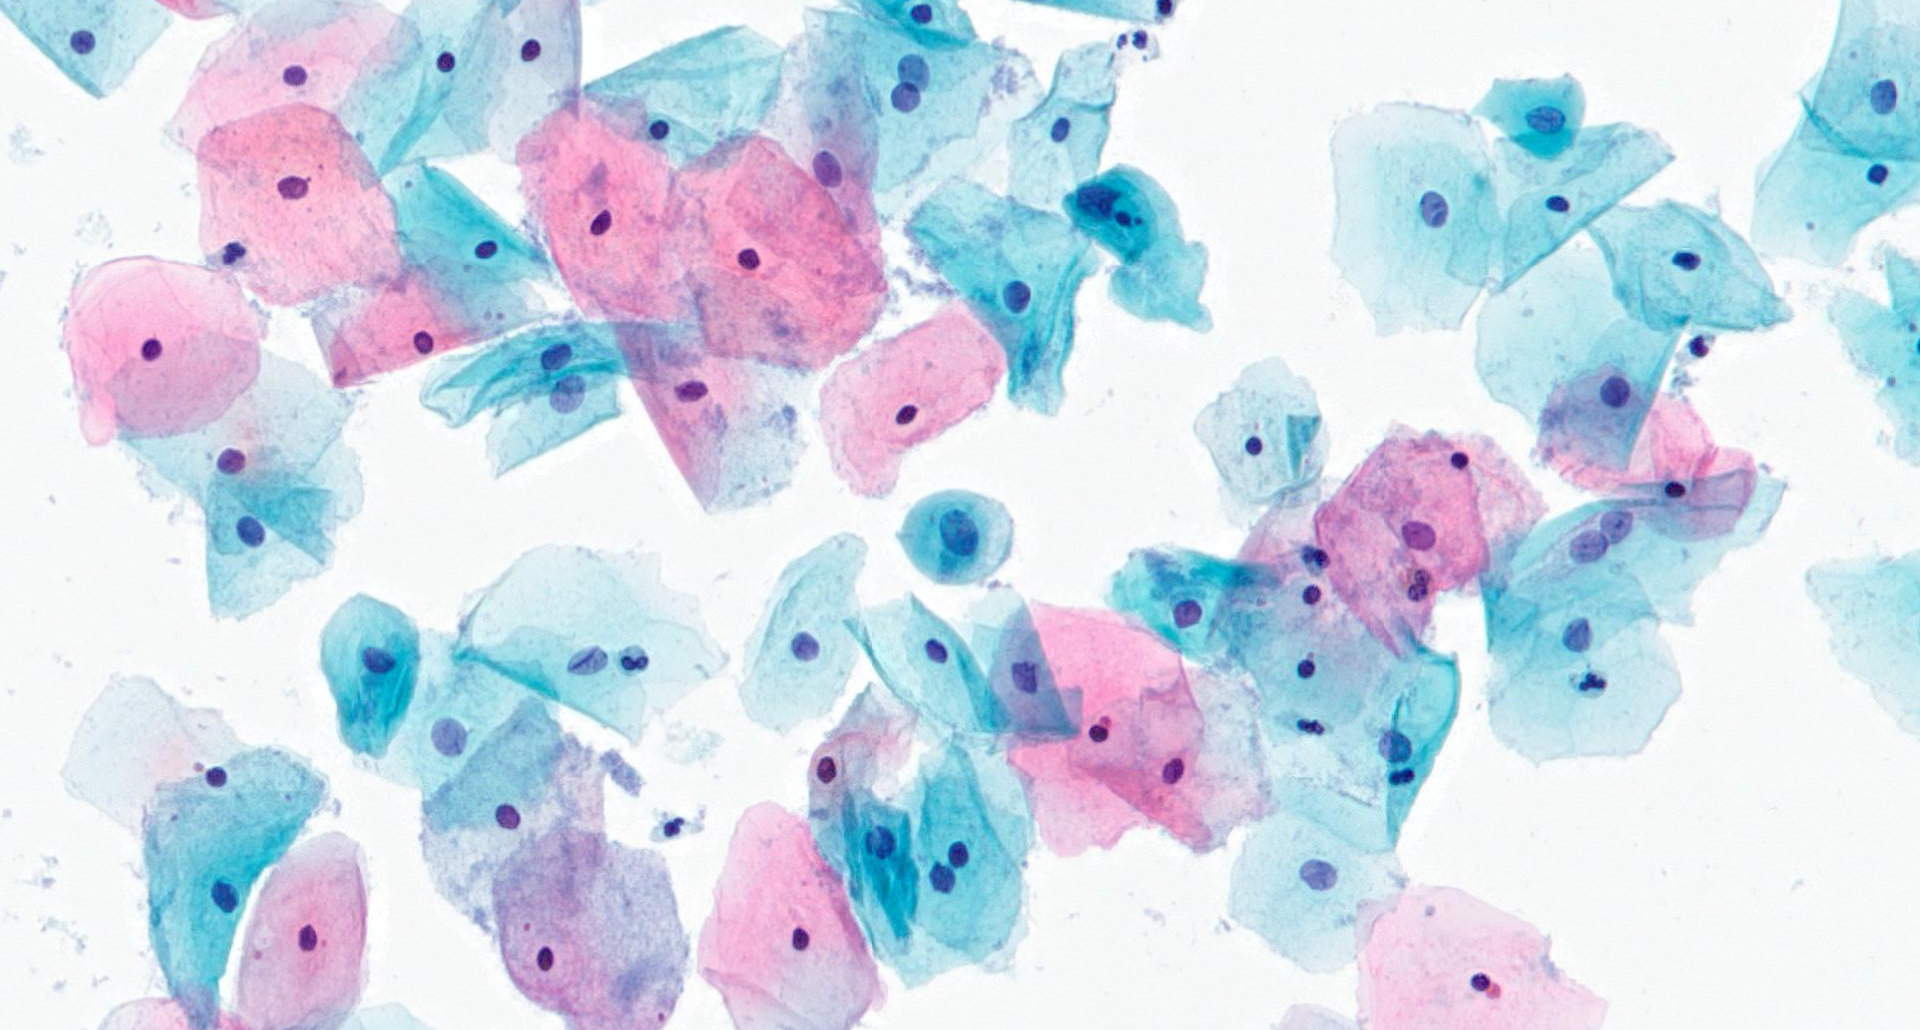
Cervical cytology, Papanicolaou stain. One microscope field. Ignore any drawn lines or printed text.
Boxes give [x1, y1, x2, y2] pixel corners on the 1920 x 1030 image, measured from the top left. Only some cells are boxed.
- [300, 534, 731, 812]: intermediate squamous cell(s)
- [410, 315, 645, 473]: intermediate squamous cell(s)
- [742, 494, 1121, 997]: intermediate squamous cell(s)
- [1225, 776, 1414, 976]: intermediate squamous cell(s)
- [1302, 74, 1509, 345]: intermediate squamous cell(s)